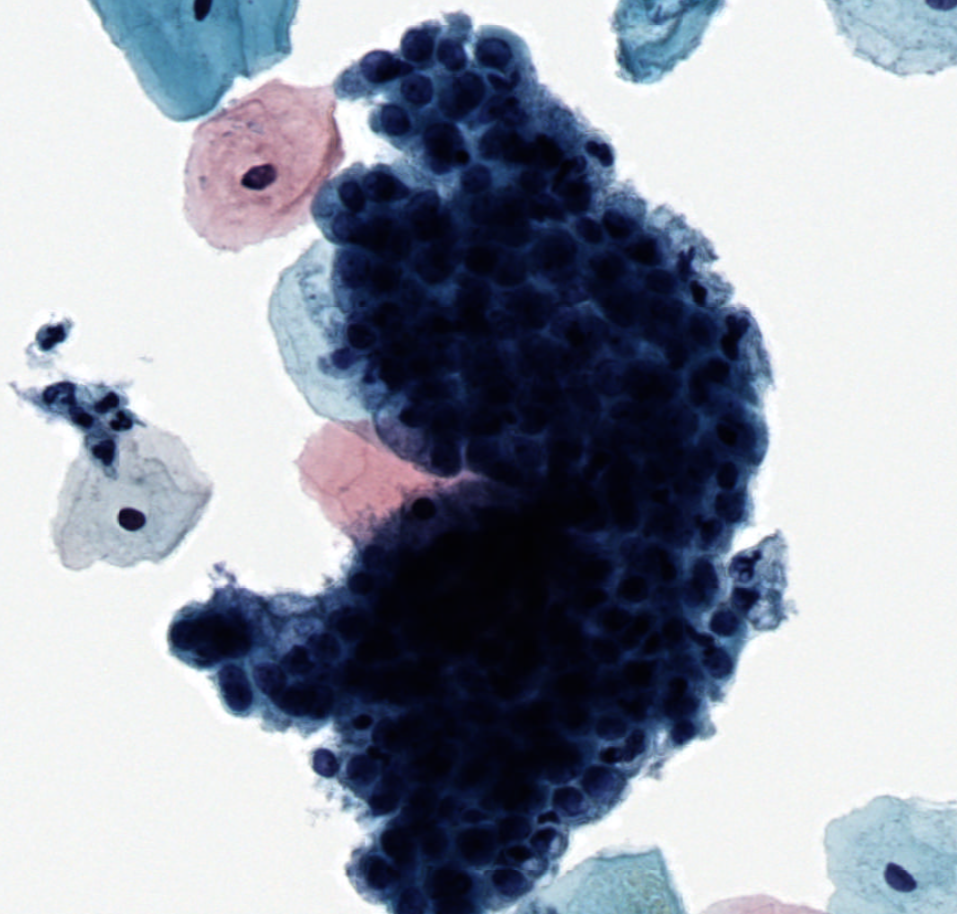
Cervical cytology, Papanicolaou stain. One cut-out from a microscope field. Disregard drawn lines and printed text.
{"finding": "endometrial cells"}